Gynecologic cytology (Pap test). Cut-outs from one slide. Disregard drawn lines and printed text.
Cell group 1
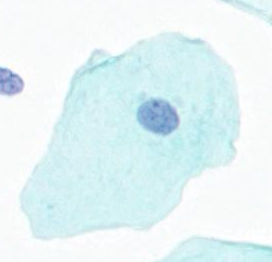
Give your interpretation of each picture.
Intermediate squamous cell(s). Category: normal cellular component.
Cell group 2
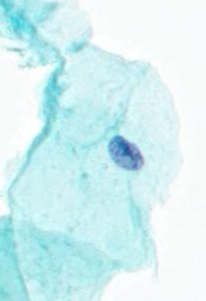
The finding here is intermediate squamous cell(s).
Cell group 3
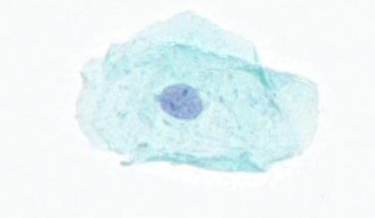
Intermediate squamous cell(s).
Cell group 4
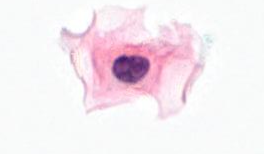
LSIL.
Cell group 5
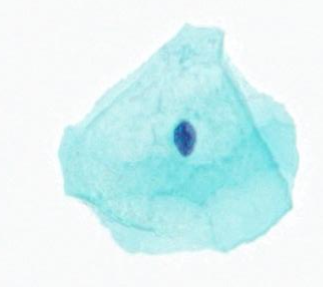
This shows intermediate squamous cell(s).